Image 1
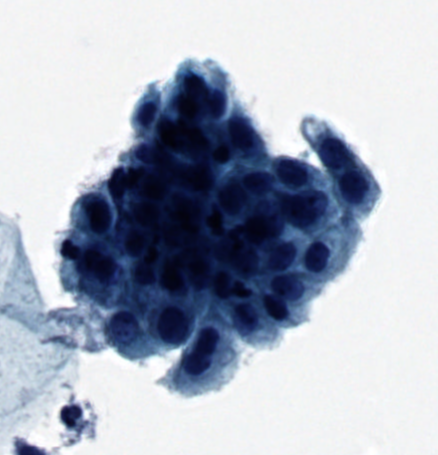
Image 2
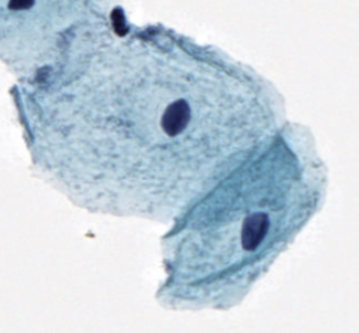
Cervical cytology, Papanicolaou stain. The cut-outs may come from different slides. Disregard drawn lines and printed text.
Image 1: parabasal cell(s)
Image 2: intermediate squamous cell(s)